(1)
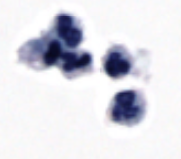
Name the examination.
Cervical Pap test under the microscope.
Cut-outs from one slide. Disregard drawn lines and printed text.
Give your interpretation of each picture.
The finding here is neutrophil(s).
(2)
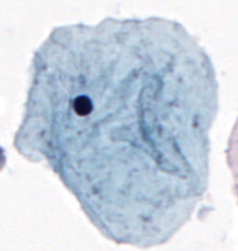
Superficial squamous cell(s).
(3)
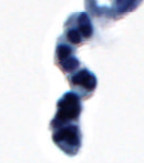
Neutrophil(s).
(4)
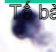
Neutrophil(s).
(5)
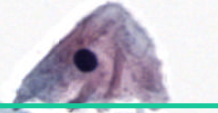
Superficial squamous cell(s).
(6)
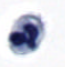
This shows neutrophil(s).